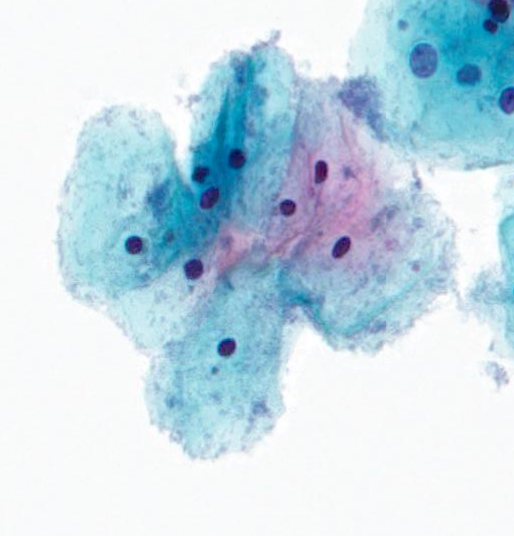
Papanicolaou-stained cervical cytology.
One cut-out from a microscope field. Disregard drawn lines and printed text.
Superficial squamous cell(s).